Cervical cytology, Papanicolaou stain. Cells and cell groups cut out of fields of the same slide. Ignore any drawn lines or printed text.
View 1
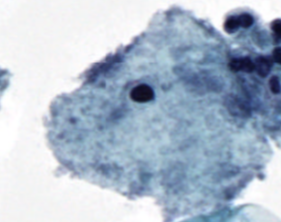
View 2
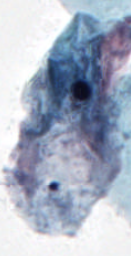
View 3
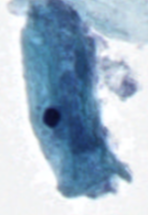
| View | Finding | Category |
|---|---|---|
| 1 | superficial squamous cell(s) | normal cellular component |
| 2 | superficial squamous cell(s) | normal cellular component |
| 3 | superficial squamous cell(s) | normal cellular component |